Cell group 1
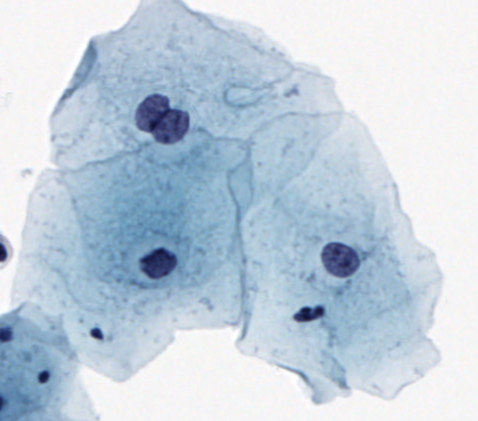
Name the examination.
Cervical Pap test under the microscope.
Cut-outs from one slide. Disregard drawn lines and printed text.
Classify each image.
This shows intermediate squamous cell(s).
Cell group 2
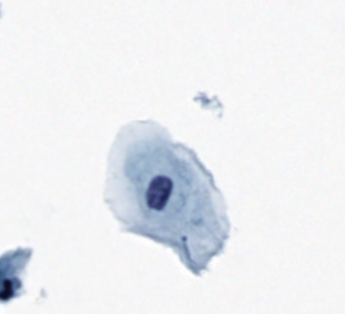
This shows intermediate squamous cell(s).
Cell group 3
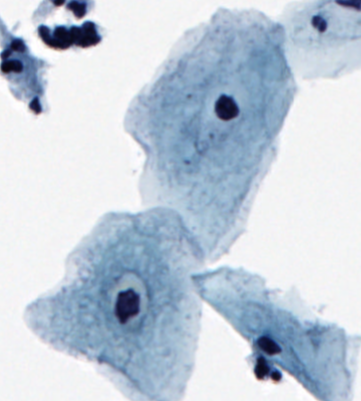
This shows superficial squamous cell(s).
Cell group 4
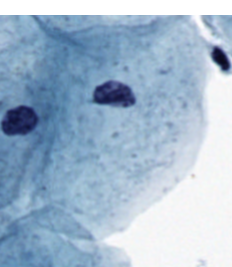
The finding here is intermediate squamous cell(s).
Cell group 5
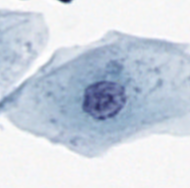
Intermediate squamous cell(s).